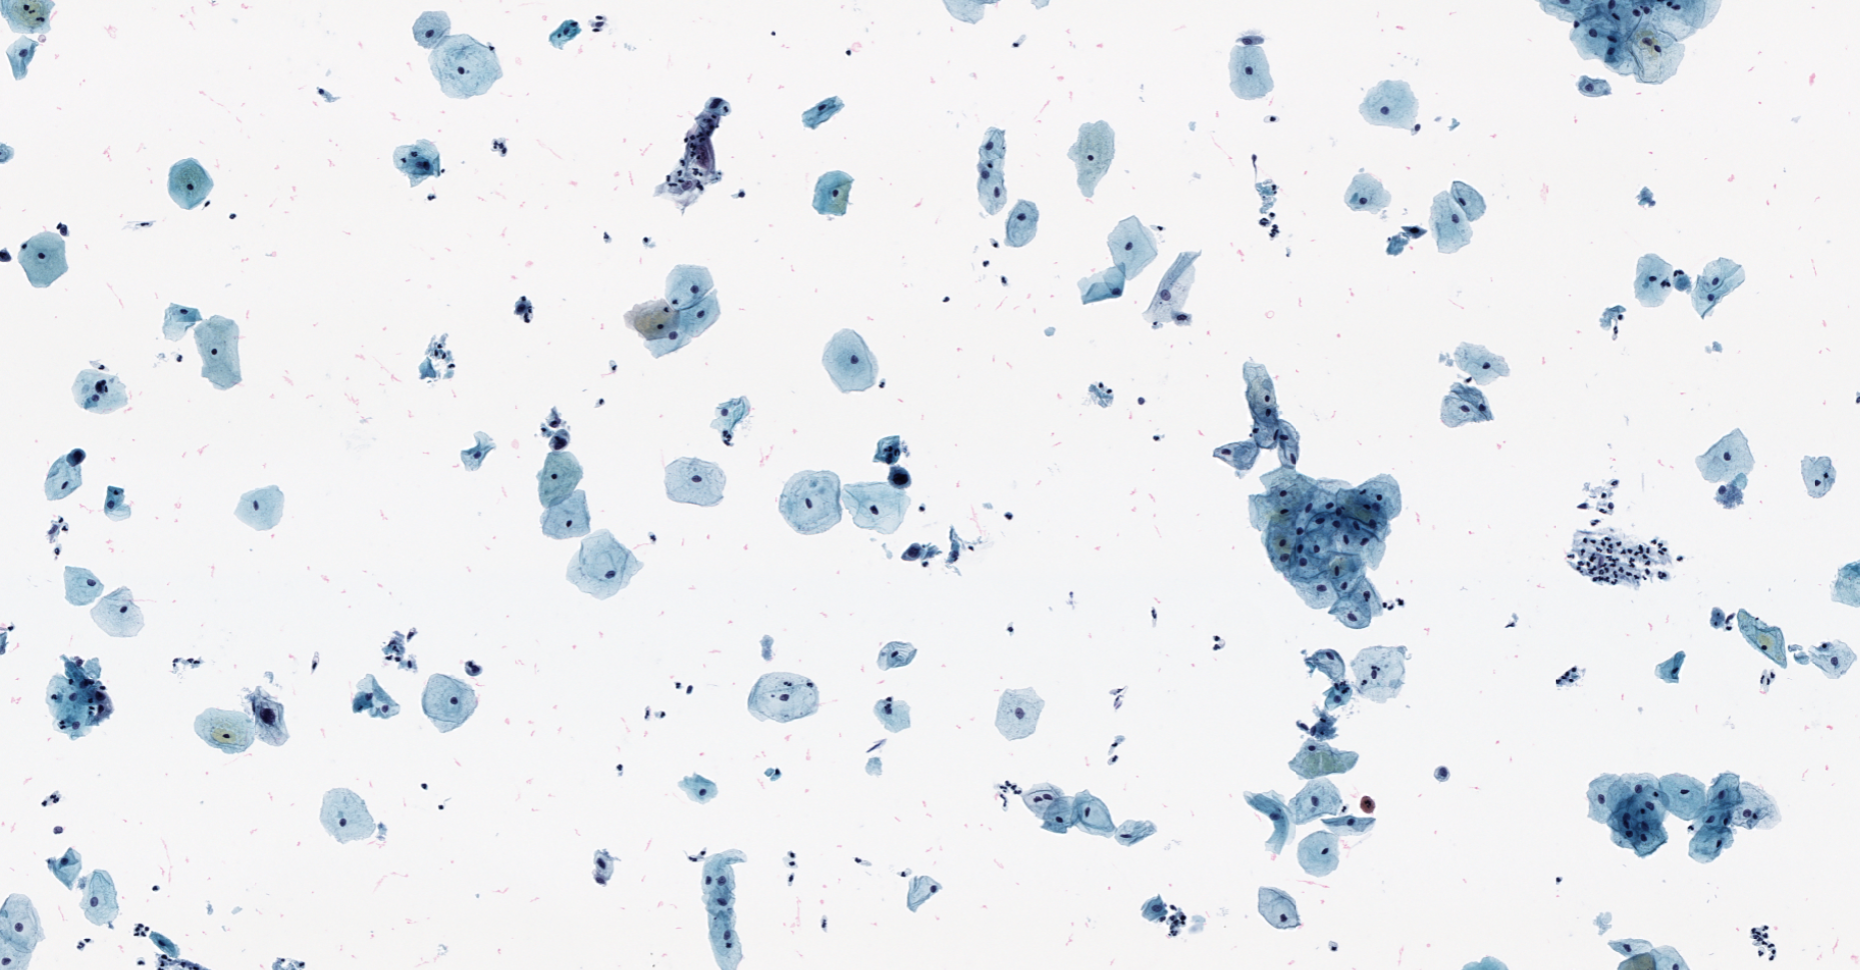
Gynecologic cytology (Pap test).
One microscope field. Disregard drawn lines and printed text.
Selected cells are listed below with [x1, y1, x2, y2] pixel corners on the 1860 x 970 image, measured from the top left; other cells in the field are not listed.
- [504, 291, 539, 323]: atypical squamous cells, cannot exclude HSIL (ASC-H)
- [849, 431, 928, 510]: atypical squamous cells, cannot exclude HSIL (ASC-H)
- [898, 538, 937, 570]: atypical squamous cells, cannot exclude HSIL (ASC-H)